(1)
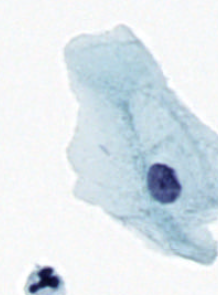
Cervical cytology, Papanicolaou stain.
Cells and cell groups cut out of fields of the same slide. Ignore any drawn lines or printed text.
Intermediate squamous cell(s). Category: normal cellular component.
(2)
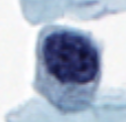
The finding here is atypical squamous cells, cannot exclude HSIL (ASC-H).
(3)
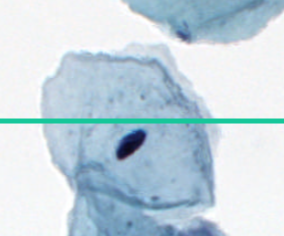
Intermediate squamous cell(s).
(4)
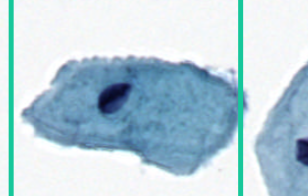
Intermediate squamous cell(s). Category: normal cellular component.
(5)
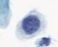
Interpretation: atypical squamous cells, cannot exclude HSIL (ASC-H).
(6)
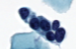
This shows squamous metaplasia.